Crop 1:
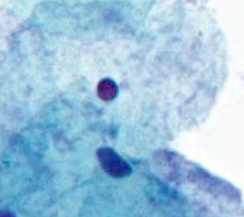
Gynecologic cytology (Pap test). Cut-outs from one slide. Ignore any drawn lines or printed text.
{"finding": "Gardnerella vaginalis", "category": "organism"}
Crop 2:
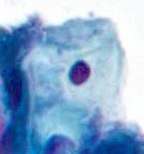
{"finding": "superficial squamous cell(s)", "category": "normal cellular component"}
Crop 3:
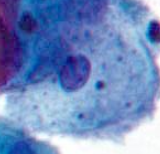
{"finding": "intermediate squamous cell(s)", "category": "normal cellular component"}
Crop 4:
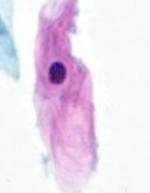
{"finding": "superficial squamous cell(s)", "category": "normal cellular component"}
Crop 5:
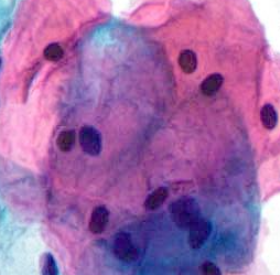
{"finding": "superficial squamous cell(s)", "category": "normal cellular component"}
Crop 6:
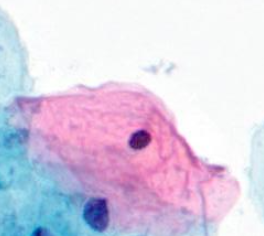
{"finding": "superficial squamous cell(s)", "category": "normal cellular component"}